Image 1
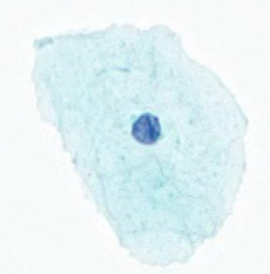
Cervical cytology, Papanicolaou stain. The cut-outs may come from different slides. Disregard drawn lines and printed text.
{"finding": "intermediate squamous cell(s)", "category": "normal cellular component"}
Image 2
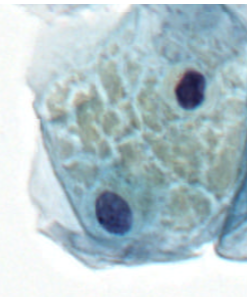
{"finding": "intermediate squamous cell(s)", "category": "normal cellular component"}
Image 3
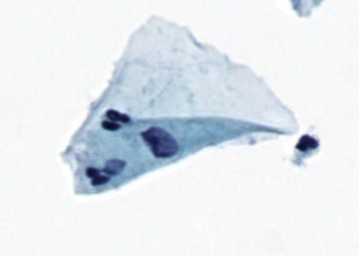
{"finding": "intermediate squamous cell(s)", "category": "normal cellular component"}
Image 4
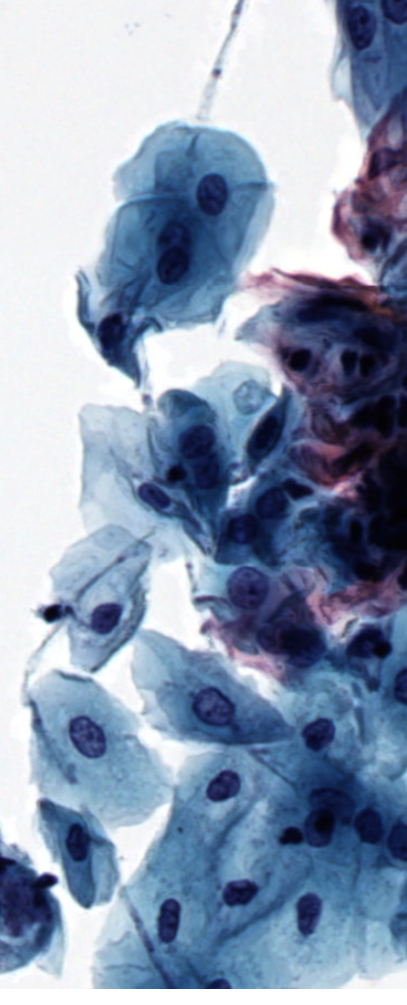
{"finding": "Candida spp.", "category": "organism"}
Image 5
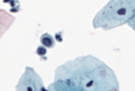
{"finding": "ASC-H", "category": "epithelial cell abnormality, squamous"}
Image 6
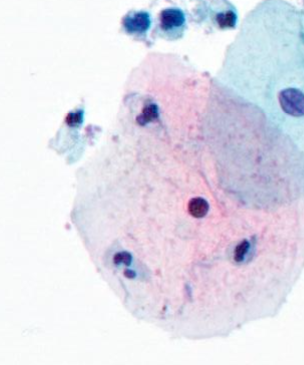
{"finding": "superficial squamous cell(s)", "category": "normal cellular component"}
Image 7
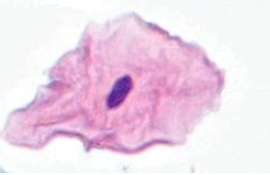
{"finding": "superficial squamous cell(s)", "category": "normal cellular component"}
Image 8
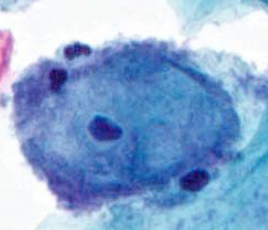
{"finding": "Gardnerella vaginalis", "category": "organism"}